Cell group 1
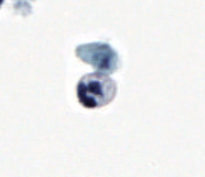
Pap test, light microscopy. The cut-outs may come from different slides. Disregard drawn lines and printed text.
Neutrophil(s).
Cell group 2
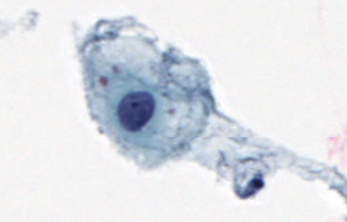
The finding here is intermediate squamous cell(s).